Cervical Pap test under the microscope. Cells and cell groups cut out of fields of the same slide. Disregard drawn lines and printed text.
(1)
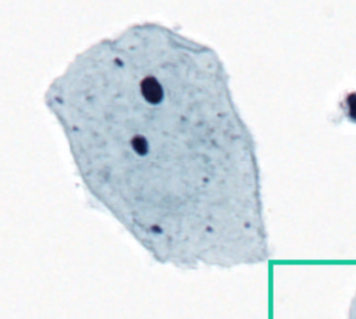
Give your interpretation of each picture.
Seen here: superficial squamous cell(s) (category: normal cellular component).
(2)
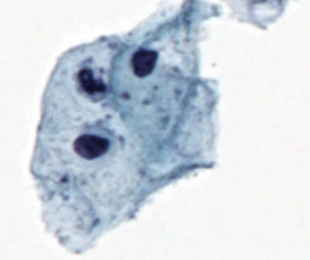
The finding here is intermediate squamous cell(s).
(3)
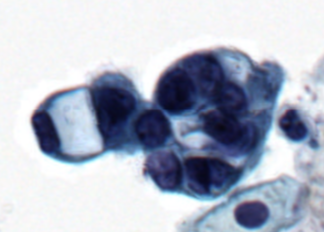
The finding here is endometrial cells.
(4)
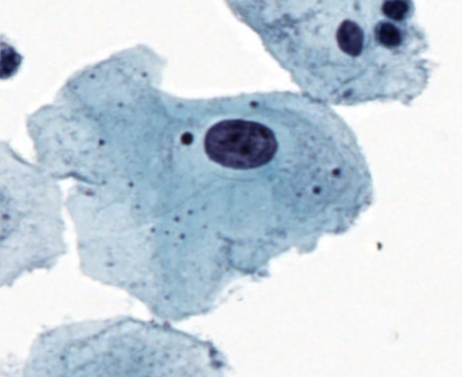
Interpretation: ASC-US.
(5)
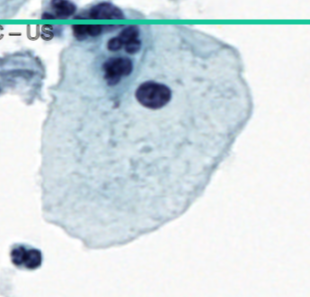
The finding here is intermediate squamous cell(s).